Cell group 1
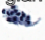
Papanicolaou-stained cervical cytology.
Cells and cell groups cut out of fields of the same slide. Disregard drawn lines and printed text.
This shows polymorphonuclear neutrophil(s).
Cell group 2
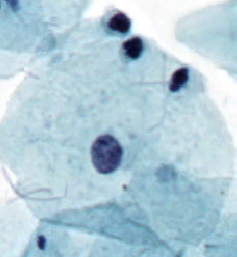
Seen here: intermediate squamous cell(s) (category: normal cellular component).